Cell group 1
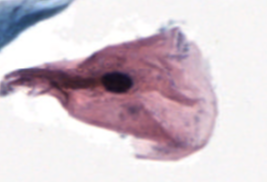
Cervical Pap test under the microscope.
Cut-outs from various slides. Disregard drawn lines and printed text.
Seen here: superficial squamous cell(s) (category: normal cellular component).
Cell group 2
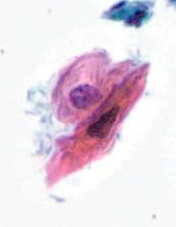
ASC-US.
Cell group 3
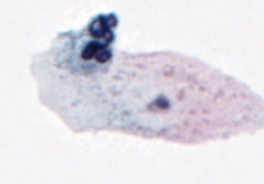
Superficial squamous cell(s). Category: normal cellular component.
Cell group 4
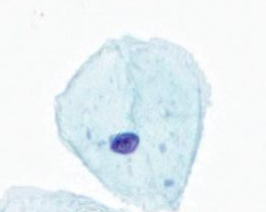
The finding here is intermediate squamous cell(s).
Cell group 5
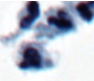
The finding here is polymorphonuclear neutrophil(s).
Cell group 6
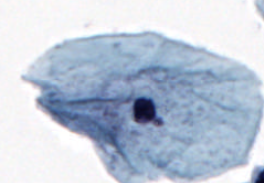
Read as superficial squamous cell(s).